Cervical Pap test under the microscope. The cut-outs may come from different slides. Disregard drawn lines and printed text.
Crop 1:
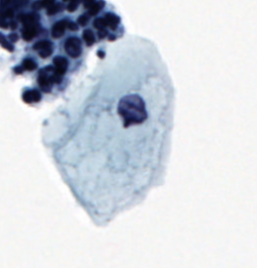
{"finding": "intermediate squamous cell(s)", "category": "normal cellular component"}
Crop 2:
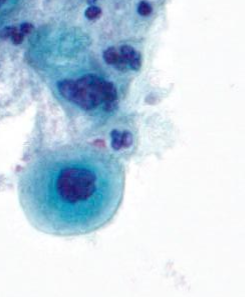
{"finding": "squamous cell carcinoma", "category": "epithelial cell abnormality, squamous"}
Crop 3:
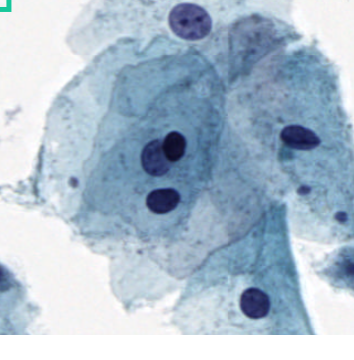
{"finding": "Gardnerella vaginalis", "category": "organism"}